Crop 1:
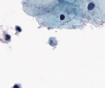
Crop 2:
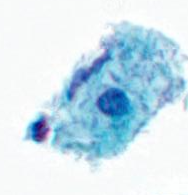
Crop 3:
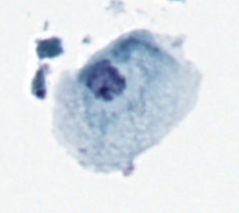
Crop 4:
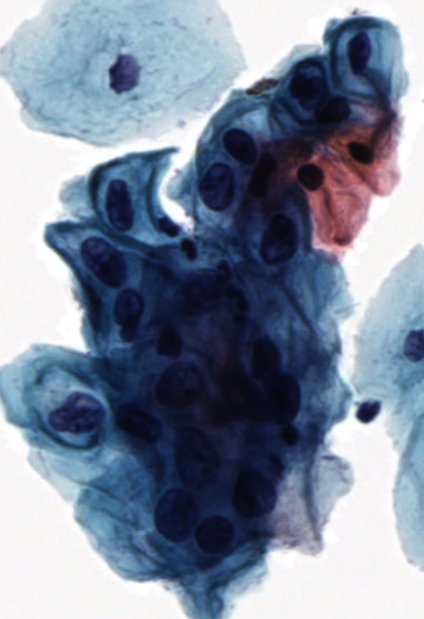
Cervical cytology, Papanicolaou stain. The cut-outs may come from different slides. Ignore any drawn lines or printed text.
Crop 1: Trichomonas vaginalis
Crop 2: intermediate squamous cell(s)
Crop 3: intermediate squamous cell(s)
Crop 4: low-grade squamous intraepithelial lesion (LSIL)